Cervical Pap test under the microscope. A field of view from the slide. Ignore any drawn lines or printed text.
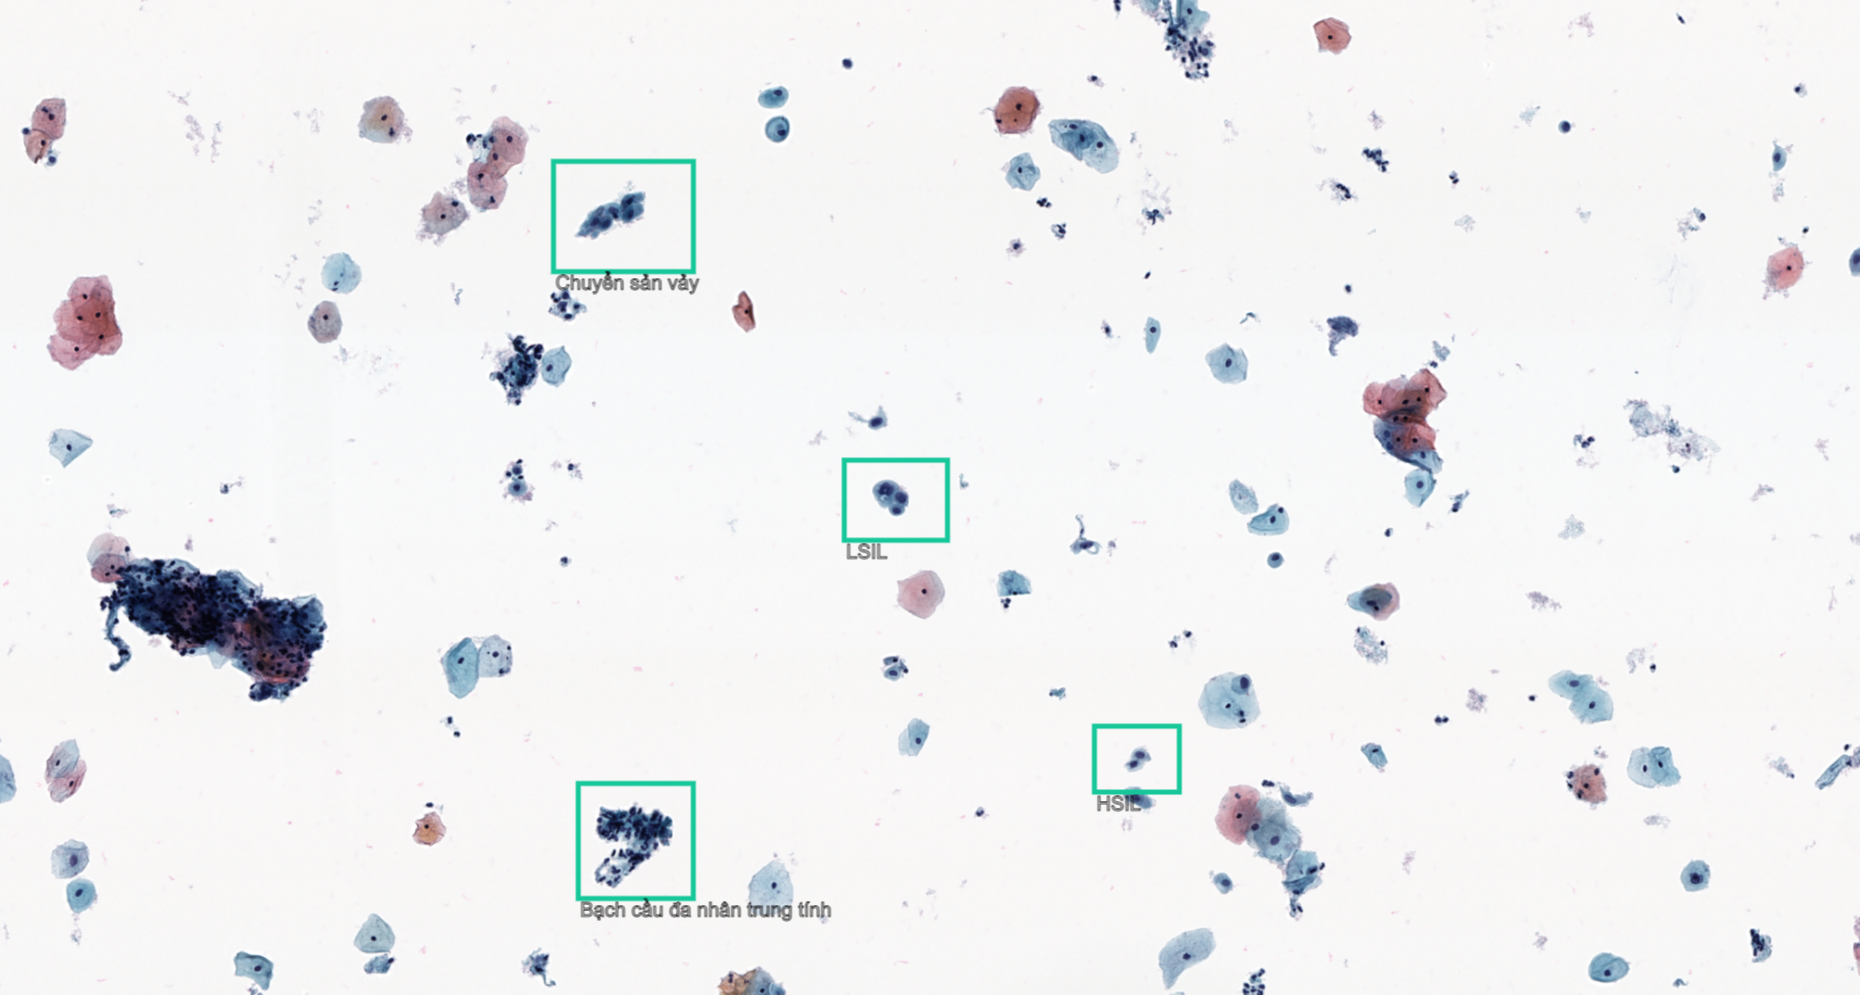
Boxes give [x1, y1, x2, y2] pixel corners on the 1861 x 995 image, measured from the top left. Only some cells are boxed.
- [554, 162, 694, 272]: squamous metaplasia
- [579, 784, 694, 899]: polymorphonuclear neutrophil(s)
- [845, 461, 948, 541]: atypical squamous cells, cannot exclude HSIL (ASC-H)
- [868, 649, 933, 696]: squamous metaplasia
- [1095, 727, 1180, 793]: atypical squamous cells, cannot exclude HSIL (ASC-H)